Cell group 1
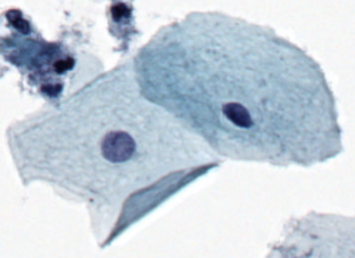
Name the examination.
Papanicolaou-stained cervical cytology.
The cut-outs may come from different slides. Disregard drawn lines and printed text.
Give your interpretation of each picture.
This shows intermediate squamous cell(s).
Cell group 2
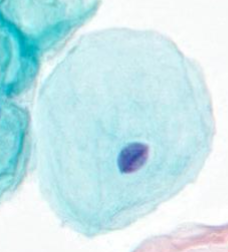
The finding here is intermediate squamous cell(s).
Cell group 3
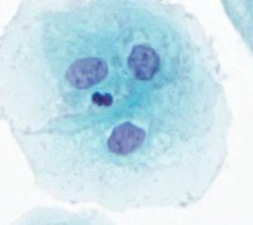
Intermediate squamous cell(s).
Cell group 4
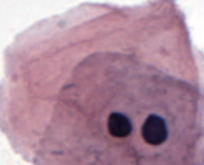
This shows superficial squamous cell(s).
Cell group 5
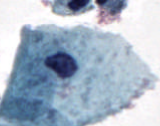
Read as intermediate squamous cell(s).
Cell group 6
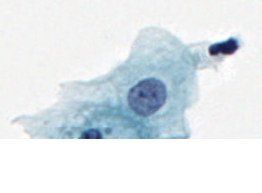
Intermediate squamous cell(s).
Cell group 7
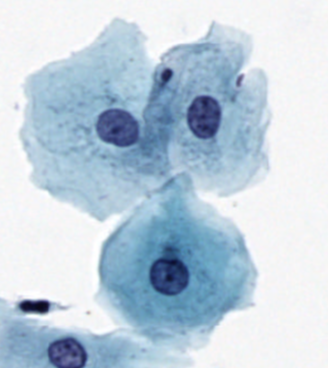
Intermediate squamous cell(s). Category: normal cellular component.
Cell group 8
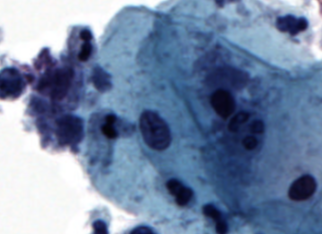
Interpretation: intermediate squamous cell(s).